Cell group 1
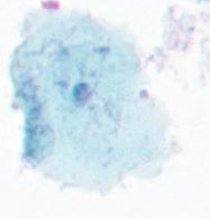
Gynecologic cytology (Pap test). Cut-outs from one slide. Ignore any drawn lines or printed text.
This shows shift in flora suggestive of bacterial vaginosis.
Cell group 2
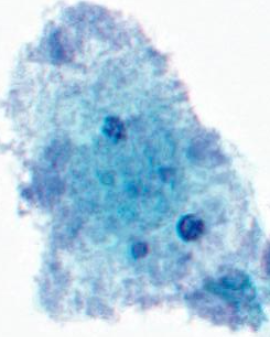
Read as shift in flora suggestive of bacterial vaginosis.
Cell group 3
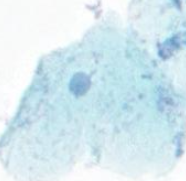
This shows superficial squamous cell(s).
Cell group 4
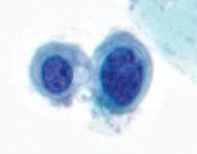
High-grade squamous intraepithelial lesion (HSIL). Category: epithelial cell abnormality, squamous.
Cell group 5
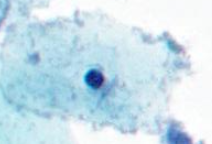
Read as superficial squamous cell(s).